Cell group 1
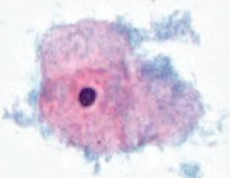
Papanicolaou-stained cervical cytology.
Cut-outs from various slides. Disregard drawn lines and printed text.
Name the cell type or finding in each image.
The finding here is Gardnerella vaginalis (shift in flora suggestive of bacterial vaginosis).
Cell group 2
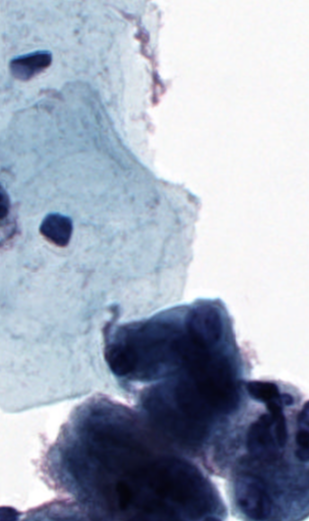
Seen here: intermediate squamous cell(s) (category: normal cellular component).
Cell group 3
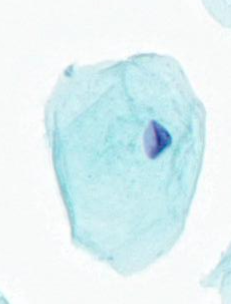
Intermediate squamous cell(s). Category: normal cellular component.
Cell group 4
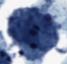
The finding here is Gardnerella vaginalis (shift in flora suggestive of bacterial vaginosis).